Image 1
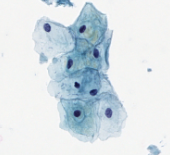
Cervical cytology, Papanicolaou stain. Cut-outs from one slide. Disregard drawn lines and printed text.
Finding: superficial squamous cell(s)
Category: normal cellular component
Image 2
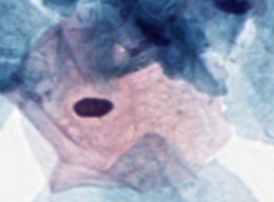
Finding: superficial squamous cell(s)
Category: normal cellular component
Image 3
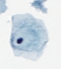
Finding: superficial squamous cell(s)
Category: normal cellular component
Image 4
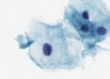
Finding: intermediate squamous cell(s)
Category: normal cellular component
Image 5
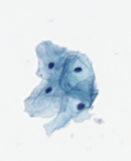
Finding: superficial squamous cell(s)
Category: normal cellular component
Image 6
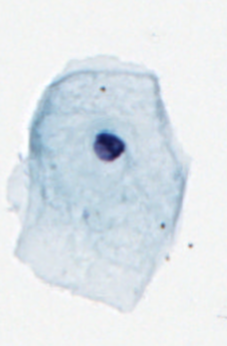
Finding: superficial squamous cell(s)
Category: normal cellular component
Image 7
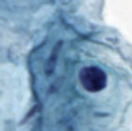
Finding: fungal organisms morphologically consistent with Candida spp.
Category: organism
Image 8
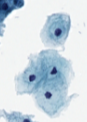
Finding: superficial squamous cell(s)
Category: normal cellular component